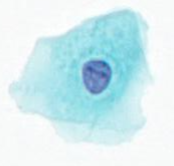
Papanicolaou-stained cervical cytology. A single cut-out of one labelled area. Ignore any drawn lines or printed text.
Finding: intermediate squamous cell(s)
Category: normal cellular component